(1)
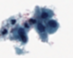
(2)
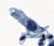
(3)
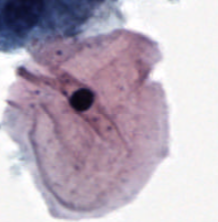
Cervical cytology, Papanicolaou stain.
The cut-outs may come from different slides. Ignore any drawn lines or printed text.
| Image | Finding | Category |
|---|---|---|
| 1 | squamous metaplasia | non-neoplastic finding |
| 2 | LSIL | epithelial cell abnormality, squamous |
| 3 | superficial squamous cell(s) | normal cellular component |